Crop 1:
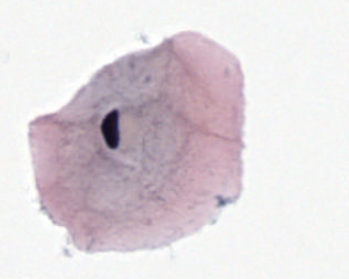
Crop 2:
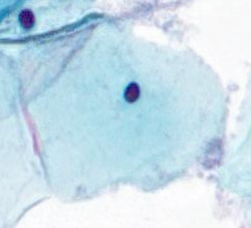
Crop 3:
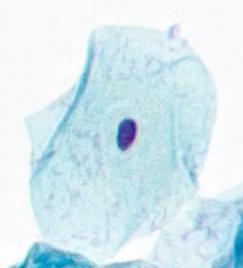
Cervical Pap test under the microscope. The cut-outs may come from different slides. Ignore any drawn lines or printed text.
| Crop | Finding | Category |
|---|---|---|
| 1 | superficial squamous cell(s) | normal cellular component |
| 2 | superficial squamous cell(s) | normal cellular component |
| 3 | atypical squamous cells of undetermined significance (ASC-US) | epithelial cell abnormality, squamous |